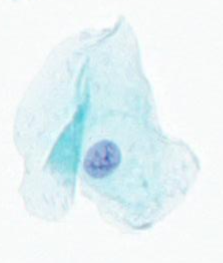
Cervical Pap test under the microscope.
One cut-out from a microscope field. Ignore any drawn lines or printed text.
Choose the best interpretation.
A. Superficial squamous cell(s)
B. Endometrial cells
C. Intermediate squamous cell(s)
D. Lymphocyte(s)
C. Intermediate squamous cell(s)